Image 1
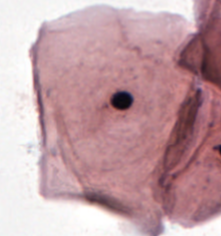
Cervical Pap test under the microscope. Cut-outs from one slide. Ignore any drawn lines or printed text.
Seen here: superficial squamous cell(s) (category: normal cellular component).
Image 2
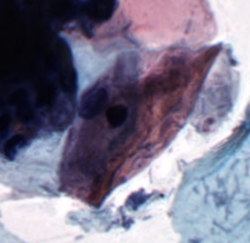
Superficial squamous cell(s). Category: normal cellular component.